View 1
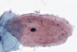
Papanicolaou-stained cervical cytology.
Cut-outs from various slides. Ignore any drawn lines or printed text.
Finding: superficial squamous cell(s)
Category: normal cellular component
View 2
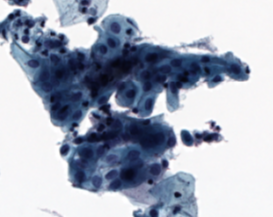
Finding: squamous metaplasia
Category: non-neoplastic finding
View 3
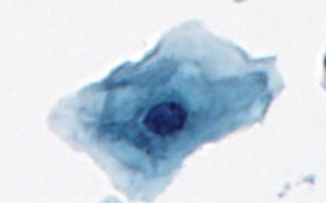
Finding: intermediate squamous cell(s)
Category: normal cellular component
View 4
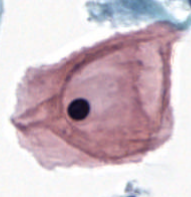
Finding: superficial squamous cell(s)
Category: normal cellular component
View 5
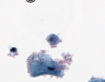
Finding: Trichomonas vaginalis
Category: organism
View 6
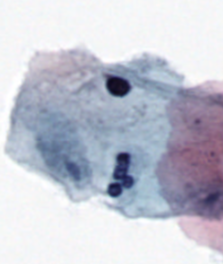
Finding: superficial squamous cell(s)
Category: normal cellular component